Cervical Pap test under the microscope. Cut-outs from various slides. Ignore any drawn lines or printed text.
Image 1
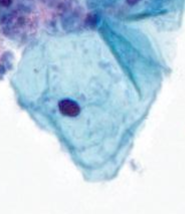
Seen here: superficial squamous cell(s) (category: normal cellular component).
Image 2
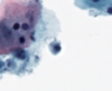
This shows Trichomonas vaginalis.